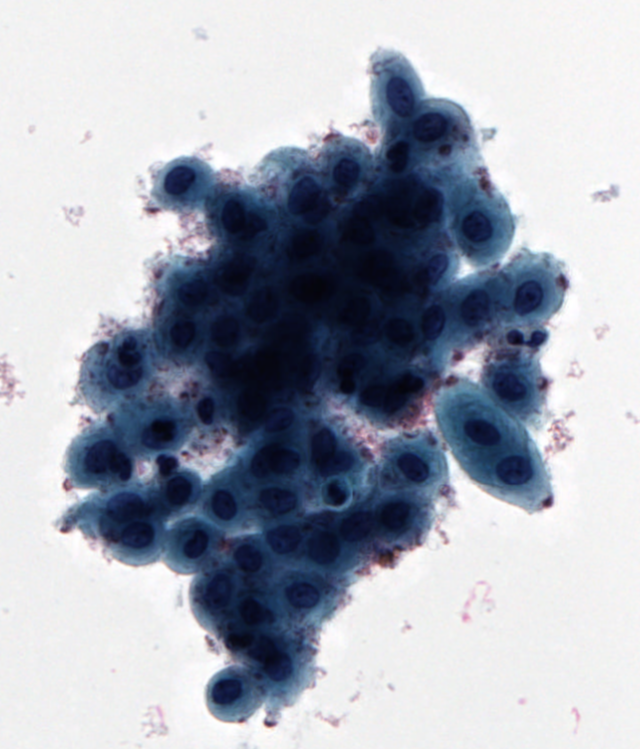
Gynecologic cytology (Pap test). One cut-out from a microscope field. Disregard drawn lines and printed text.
Finding: parabasal cell(s)
Category: normal cellular component